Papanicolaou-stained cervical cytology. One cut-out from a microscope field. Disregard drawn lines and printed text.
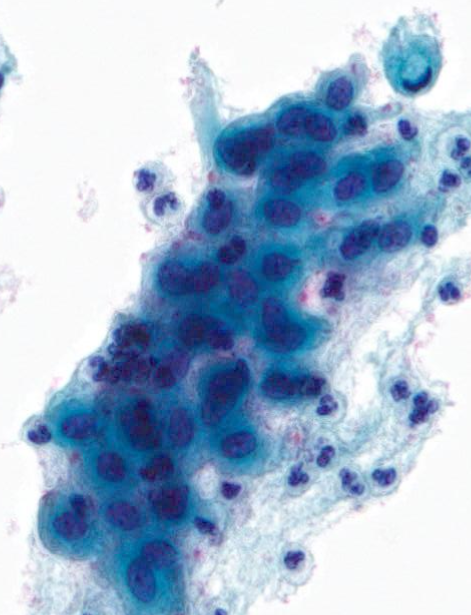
The finding here is atypical squamous cells, cannot exclude HSIL (ASC-H).